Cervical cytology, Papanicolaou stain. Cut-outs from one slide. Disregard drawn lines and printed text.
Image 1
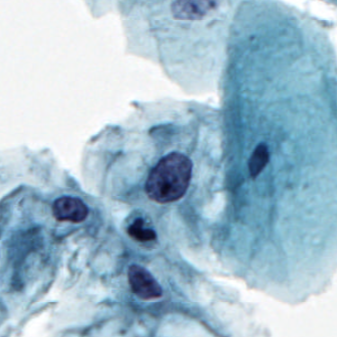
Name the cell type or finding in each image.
Interpretation: squamous cell(s) with repair.
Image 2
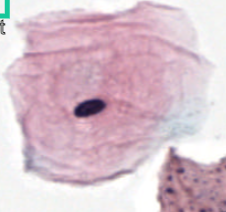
Superficial squamous cell(s). Category: normal cellular component.
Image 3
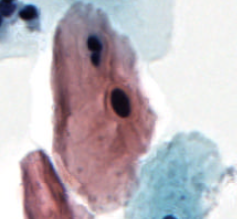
Superficial squamous cell(s). Category: normal cellular component.
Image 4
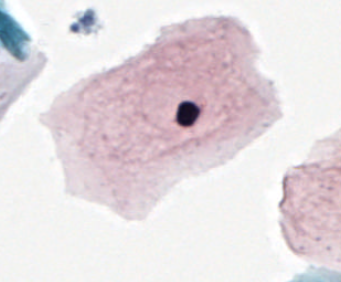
This shows superficial squamous cell(s).
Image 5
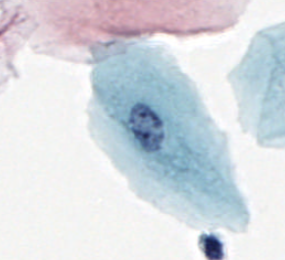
The finding here is intermediate squamous cell(s).
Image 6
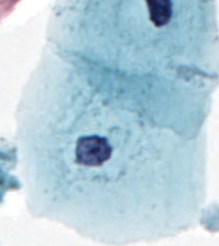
Intermediate squamous cell(s).